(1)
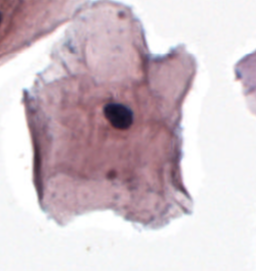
Cervical Pap test under the microscope.
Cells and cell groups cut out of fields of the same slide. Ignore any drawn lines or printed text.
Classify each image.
Superficial squamous cell(s).
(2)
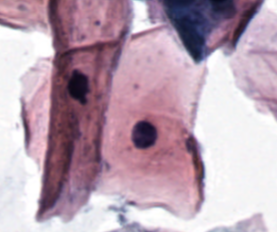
Superficial squamous cell(s).
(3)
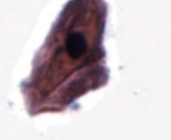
Seen here: superficial squamous cell(s) (category: normal cellular component).
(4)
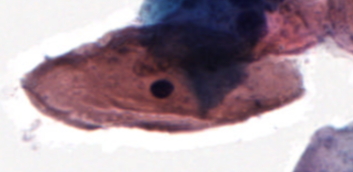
This shows superficial squamous cell(s).